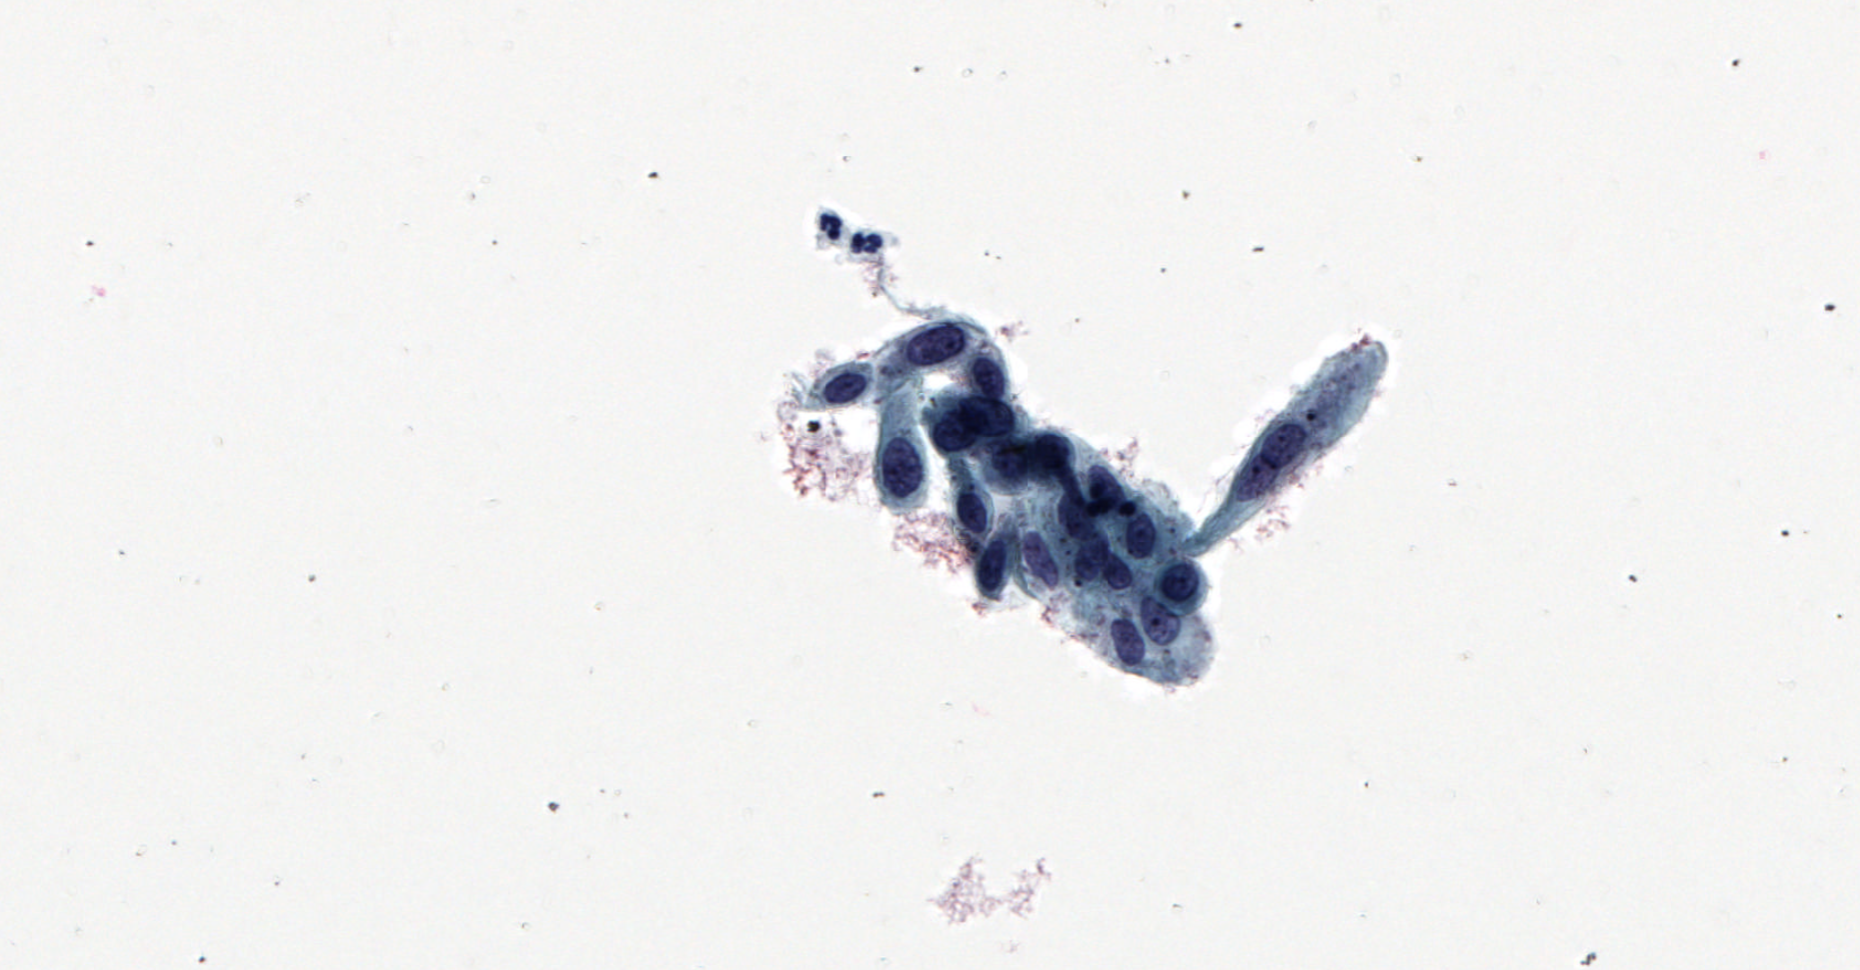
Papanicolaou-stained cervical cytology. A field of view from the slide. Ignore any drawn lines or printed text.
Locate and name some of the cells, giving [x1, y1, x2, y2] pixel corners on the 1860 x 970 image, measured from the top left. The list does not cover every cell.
1. HSIL: [717, 201, 1552, 828]